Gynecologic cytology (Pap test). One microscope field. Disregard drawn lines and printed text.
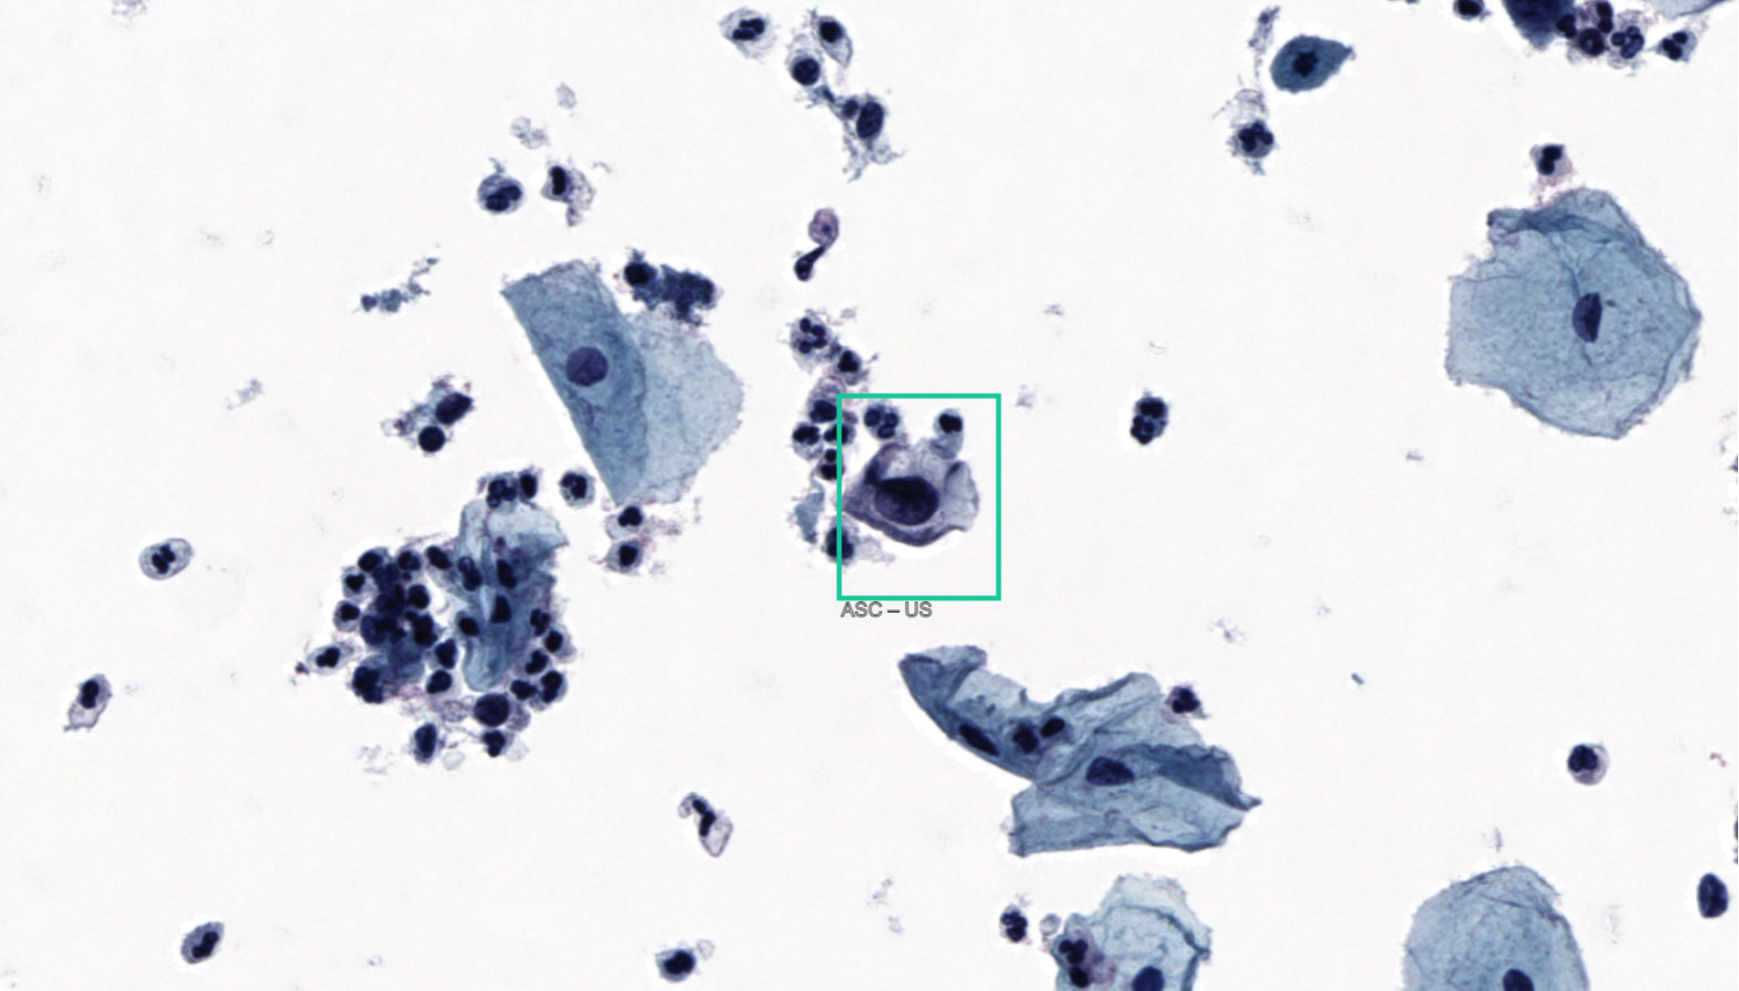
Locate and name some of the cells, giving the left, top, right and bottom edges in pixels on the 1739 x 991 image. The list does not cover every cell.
- left=840, top=396, right=999, bottom=599: low-grade squamous intraepithelial lesion (LSIL)